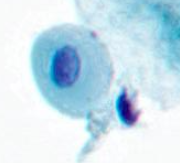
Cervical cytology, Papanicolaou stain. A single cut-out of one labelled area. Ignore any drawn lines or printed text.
Squamous metaplasia.